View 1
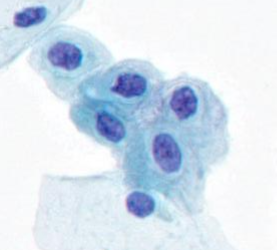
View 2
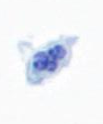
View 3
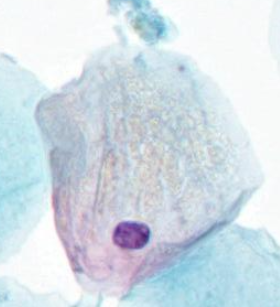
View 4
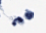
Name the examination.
Gynecologic cytology (Pap test).
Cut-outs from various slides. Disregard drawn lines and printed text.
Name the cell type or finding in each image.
View 1: squamous metaplasia
View 2: polymorphonuclear neutrophil(s)
View 3: superficial squamous cell(s)
View 4: polymorphonuclear neutrophil(s)